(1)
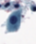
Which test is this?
Gynecologic cytology (Pap test).
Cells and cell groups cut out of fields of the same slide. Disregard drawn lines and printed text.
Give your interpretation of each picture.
Seen here: squamous metaplasia (category: non-neoplastic finding).
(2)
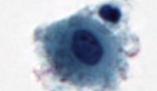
The finding here is parabasal cell(s).
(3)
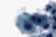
This shows parabasal cell(s).